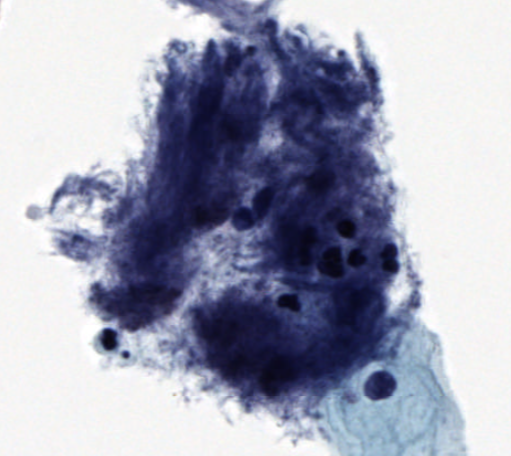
Pap test, light microscopy.
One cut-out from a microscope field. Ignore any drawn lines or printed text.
Finding: bacteria morphologically consistent with Actinomyces spp.
Category: organism